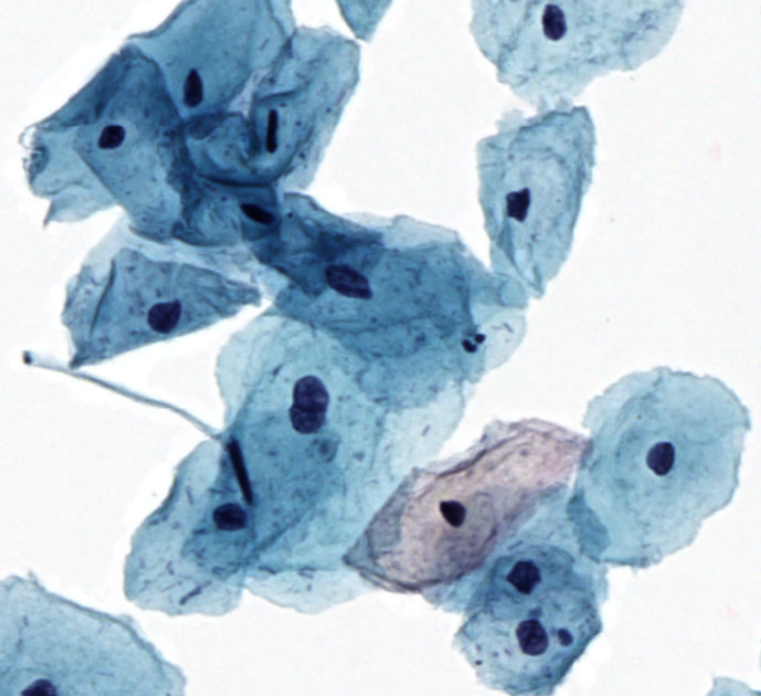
Papanicolaou-stained cervical cytology.
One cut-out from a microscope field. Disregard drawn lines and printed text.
The finding here is intermediate squamous cell(s).